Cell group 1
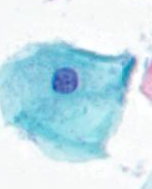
Cervical cytology, Papanicolaou stain.
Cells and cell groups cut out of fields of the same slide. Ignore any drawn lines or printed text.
Intermediate squamous cell(s). Category: normal cellular component.
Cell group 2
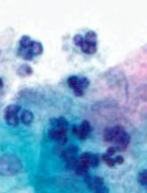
The finding here is neutrophil(s).
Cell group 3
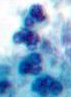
Neutrophil(s).
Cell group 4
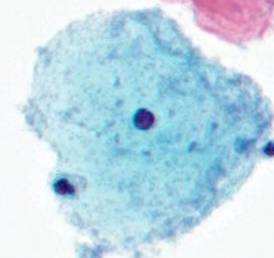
The finding here is superficial squamous cell(s).
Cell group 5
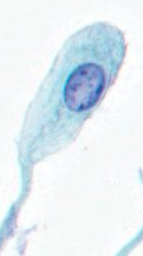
Squamous metaplasia. Category: non-neoplastic finding.
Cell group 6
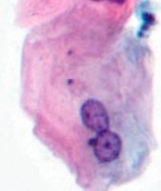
The finding here is ASC-US.
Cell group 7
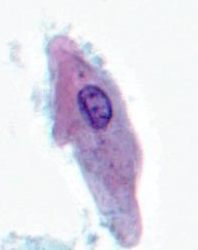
ASC-US. Category: epithelial cell abnormality, squamous.
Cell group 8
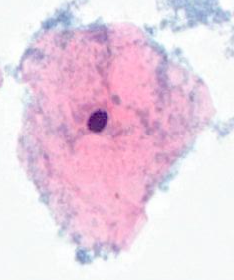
Superficial squamous cell(s). Category: normal cellular component.